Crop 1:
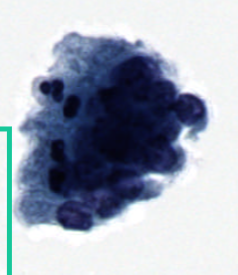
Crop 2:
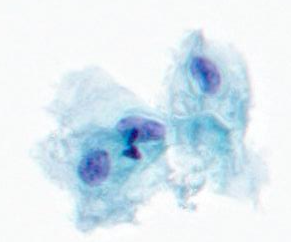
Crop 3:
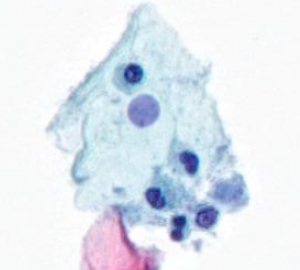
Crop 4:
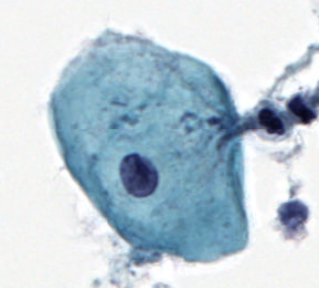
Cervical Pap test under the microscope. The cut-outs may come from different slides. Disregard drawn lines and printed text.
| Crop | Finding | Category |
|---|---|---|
| 1 | endocervical cell(s) | normal cellular component |
| 2 | intermediate squamous cell(s) | normal cellular component |
| 3 | intermediate squamous cell(s) | normal cellular component |
| 4 | intermediate squamous cell(s) | normal cellular component |